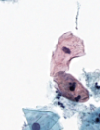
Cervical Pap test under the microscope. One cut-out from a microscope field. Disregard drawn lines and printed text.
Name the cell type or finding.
The finding here is superficial squamous cell(s).